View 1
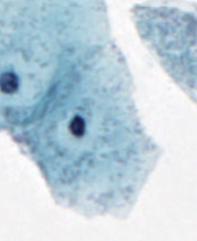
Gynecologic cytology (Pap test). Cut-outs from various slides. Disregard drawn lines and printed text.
Read as superficial squamous cell(s).
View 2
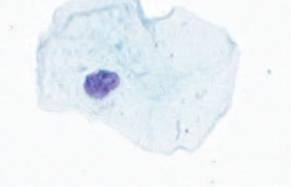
Read as intermediate squamous cell(s).
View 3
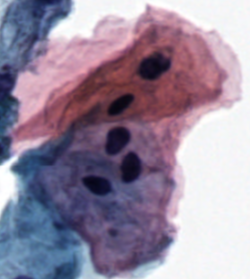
The finding here is superficial squamous cell(s).
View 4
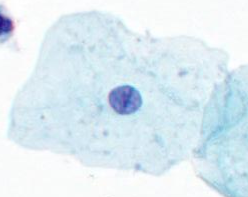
Read as intermediate squamous cell(s).